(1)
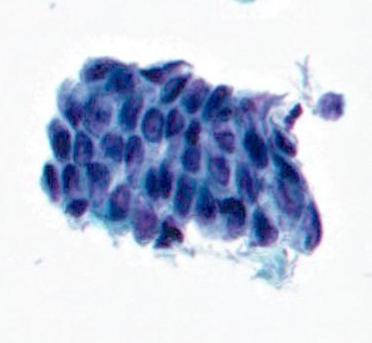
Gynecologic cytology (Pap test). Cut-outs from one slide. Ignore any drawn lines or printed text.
The finding here is endocervical glandular cell(s).
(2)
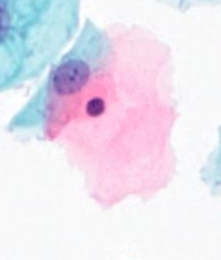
Interpretation: superficial squamous cell(s).
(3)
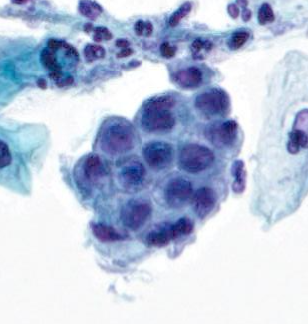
Seen here: endocervical glandular cell(s) (category: normal cellular component).
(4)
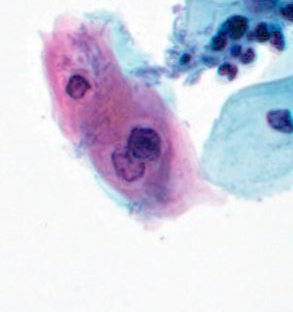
Low-grade squamous intraepithelial lesion (LSIL). Category: epithelial cell abnormality, squamous.